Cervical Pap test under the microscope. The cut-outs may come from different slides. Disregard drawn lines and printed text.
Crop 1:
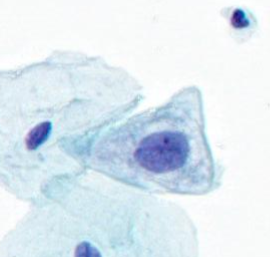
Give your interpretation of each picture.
This shows atypical squamous cells of undetermined significance (ASC-US).
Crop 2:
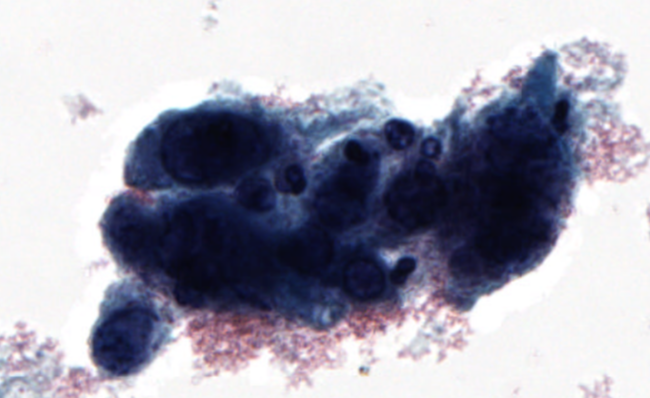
Seen here: HSV-infected cell(s) (category: organism).